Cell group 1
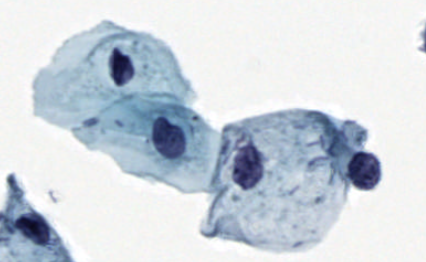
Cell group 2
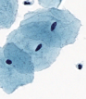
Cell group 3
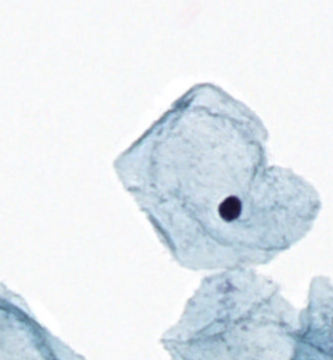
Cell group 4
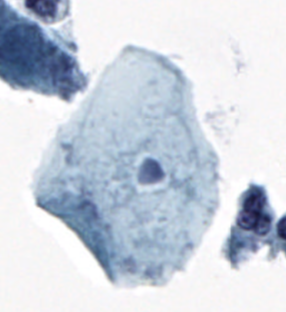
Pap test, light microscopy.
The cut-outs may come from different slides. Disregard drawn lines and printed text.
Cell group 1: intermediate squamous cell(s)
Cell group 2: superficial squamous cell(s)
Cell group 3: superficial squamous cell(s)
Cell group 4: superficial squamous cell(s)